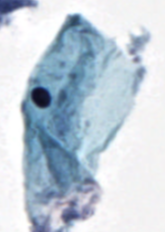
Gynecologic cytology (Pap test).
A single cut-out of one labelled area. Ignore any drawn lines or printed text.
Seen here: superficial squamous cell(s) (category: normal cellular component).